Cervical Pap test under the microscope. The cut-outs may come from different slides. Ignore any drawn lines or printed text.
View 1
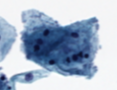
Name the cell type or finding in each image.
Interpretation: Gardnerella vaginalis.
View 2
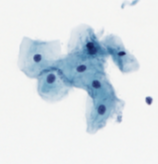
This shows intermediate squamous cell(s).
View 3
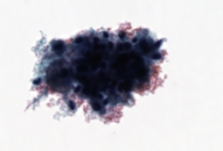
Seen here: squamous cell carcinoma (category: epithelial cell abnormality, squamous).
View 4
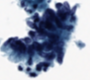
Endocervical cell(s).
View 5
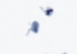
Read as Trichomonas vaginalis.
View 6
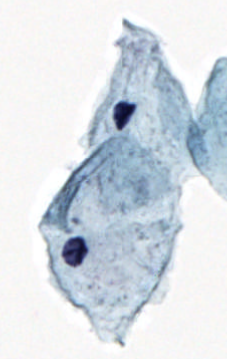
Seen here: superficial squamous cell(s) (category: normal cellular component).